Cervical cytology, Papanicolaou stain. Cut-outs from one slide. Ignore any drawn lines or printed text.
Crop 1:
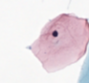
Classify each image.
This shows superficial squamous cell(s).
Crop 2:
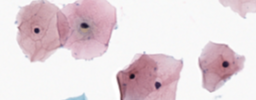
This shows superficial squamous cell(s).
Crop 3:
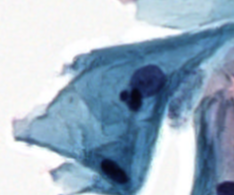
Intermediate squamous cell(s).
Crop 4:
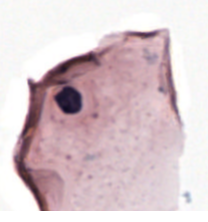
The finding here is superficial squamous cell(s).
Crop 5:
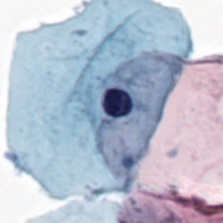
Interpretation: intermediate squamous cell(s).